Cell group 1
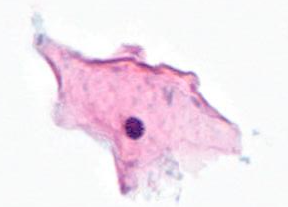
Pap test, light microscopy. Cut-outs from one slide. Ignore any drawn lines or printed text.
{"finding": "superficial squamous cell(s)", "category": "normal cellular component"}
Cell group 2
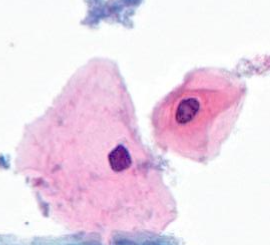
{"finding": "ASC-US", "category": "epithelial cell abnormality, squamous"}
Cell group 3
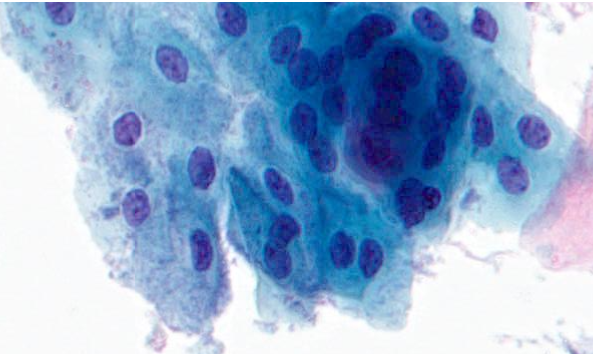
{"finding": "ASC-US", "category": "epithelial cell abnormality, squamous"}
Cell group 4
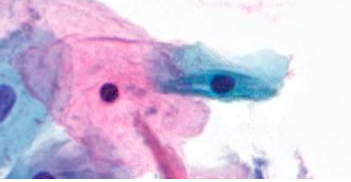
{"finding": "superficial squamous cell(s)", "category": "normal cellular component"}
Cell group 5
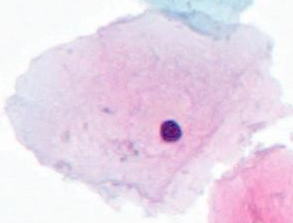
{"finding": "superficial squamous cell(s)", "category": "normal cellular component"}
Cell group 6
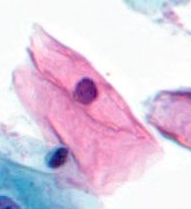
{"finding": "superficial squamous cell(s)", "category": "normal cellular component"}